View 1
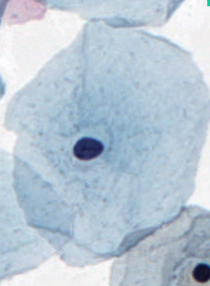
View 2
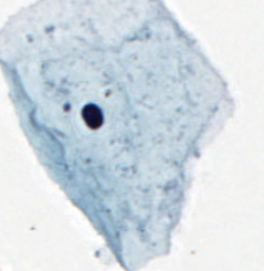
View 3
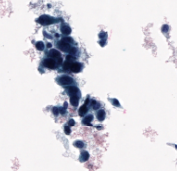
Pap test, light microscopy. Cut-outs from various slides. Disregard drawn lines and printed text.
View 1: intermediate squamous cell(s)
View 2: superficial squamous cell(s)
View 3: high-grade squamous intraepithelial lesion (HSIL)